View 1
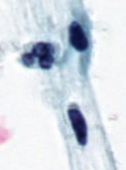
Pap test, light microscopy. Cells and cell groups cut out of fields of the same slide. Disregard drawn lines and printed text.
The finding here is polymorphonuclear neutrophil(s).
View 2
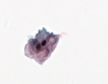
Interpretation: superficial squamous cell(s).
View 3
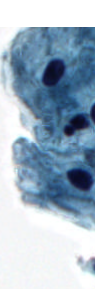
Intermediate squamous cell(s).
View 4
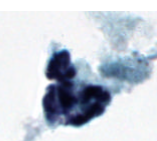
This shows polymorphonuclear neutrophil(s).
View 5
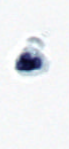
Interpretation: polymorphonuclear neutrophil(s).